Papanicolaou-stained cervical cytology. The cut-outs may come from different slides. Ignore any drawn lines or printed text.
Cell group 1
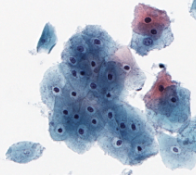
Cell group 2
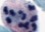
Cell group 1: squamous cell(s) with a perinuclear halo
Cell group 2: polymorphonuclear neutrophil(s)